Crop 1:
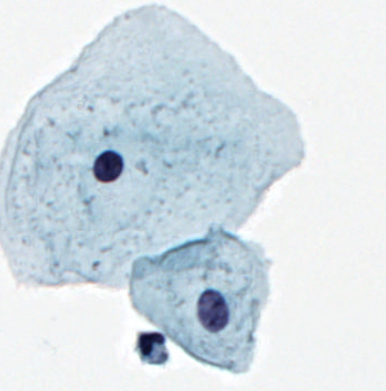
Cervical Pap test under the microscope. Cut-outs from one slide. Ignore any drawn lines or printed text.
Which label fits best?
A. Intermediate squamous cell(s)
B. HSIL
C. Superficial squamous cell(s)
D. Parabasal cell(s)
A. Intermediate squamous cell(s)
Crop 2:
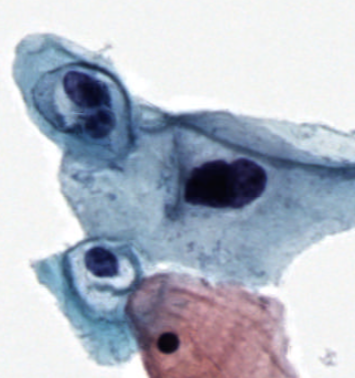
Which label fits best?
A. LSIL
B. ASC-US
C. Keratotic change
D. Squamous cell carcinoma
A. LSIL